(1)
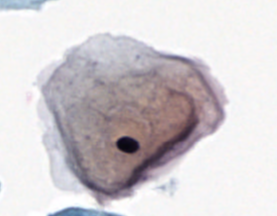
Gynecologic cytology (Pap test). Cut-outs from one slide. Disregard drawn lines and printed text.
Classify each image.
Superficial squamous cell(s).
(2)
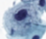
Seen here: ASC-US (category: epithelial cell abnormality, squamous).
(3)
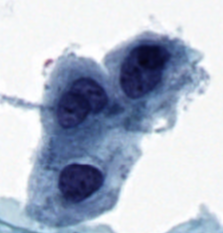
Read as squamous metaplasia.
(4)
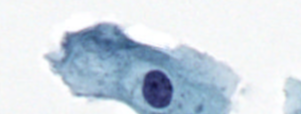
This shows intermediate squamous cell(s).